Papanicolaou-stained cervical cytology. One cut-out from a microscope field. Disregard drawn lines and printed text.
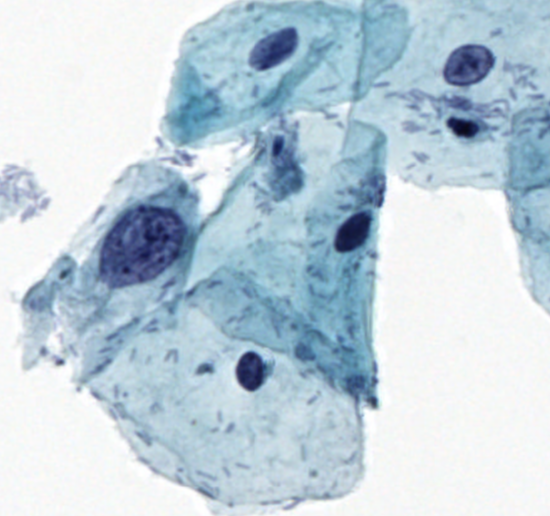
{"finding": "LSIL", "category": "epithelial cell abnormality, squamous"}